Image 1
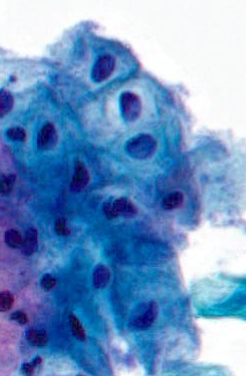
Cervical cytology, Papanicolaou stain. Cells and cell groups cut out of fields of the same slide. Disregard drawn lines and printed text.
Finding: ASC-US
Category: epithelial cell abnormality, squamous
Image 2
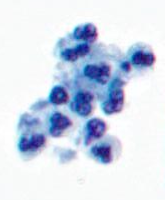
Finding: polymorphonuclear neutrophil(s)
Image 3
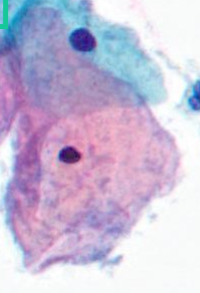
Finding: superficial squamous cell(s)
Category: normal cellular component
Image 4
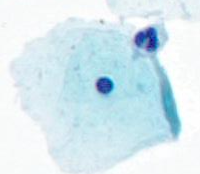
Finding: intermediate squamous cell(s)
Category: normal cellular component
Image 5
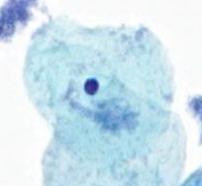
Finding: intermediate squamous cell(s)
Category: normal cellular component
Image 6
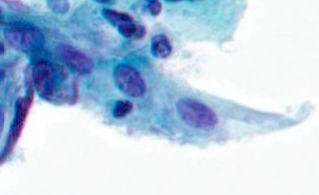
Finding: squamous metaplasia
Category: non-neoplastic finding